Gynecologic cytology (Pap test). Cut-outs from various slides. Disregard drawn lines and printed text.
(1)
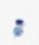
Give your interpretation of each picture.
The finding here is Trichomonas vaginalis.
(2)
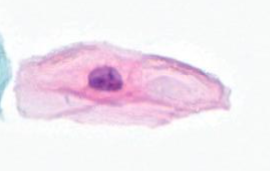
Superficial squamous cell(s). Category: normal cellular component.
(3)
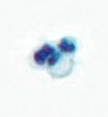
Polymorphonuclear neutrophil(s).